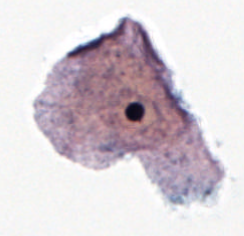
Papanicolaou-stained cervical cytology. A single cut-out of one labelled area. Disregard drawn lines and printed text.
Interpretation: superficial squamous cell(s).